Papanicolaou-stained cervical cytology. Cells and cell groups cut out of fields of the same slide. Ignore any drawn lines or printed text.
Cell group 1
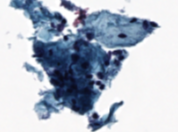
Seen here: shift in flora suggestive of bacterial vaginosis (category: organism).
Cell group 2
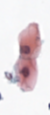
Keratotic change.
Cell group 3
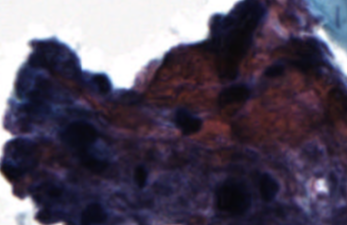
Interpretation: shift in flora suggestive of bacterial vaginosis.
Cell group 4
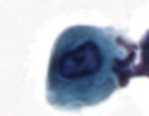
Read as squamous metaplasia.